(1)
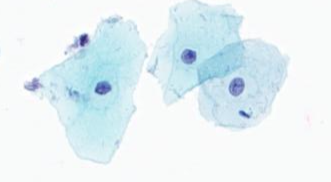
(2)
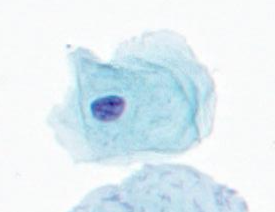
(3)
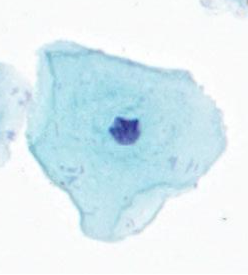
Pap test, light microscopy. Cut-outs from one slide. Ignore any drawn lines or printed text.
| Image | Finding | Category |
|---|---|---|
| 1 | intermediate squamous cell(s) | normal cellular component |
| 2 | intermediate squamous cell(s) | normal cellular component |
| 3 | intermediate squamous cell(s) | normal cellular component |